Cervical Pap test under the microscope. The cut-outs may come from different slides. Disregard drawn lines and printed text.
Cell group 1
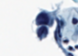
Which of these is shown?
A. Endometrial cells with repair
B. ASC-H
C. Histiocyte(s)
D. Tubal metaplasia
B. ASC-H
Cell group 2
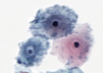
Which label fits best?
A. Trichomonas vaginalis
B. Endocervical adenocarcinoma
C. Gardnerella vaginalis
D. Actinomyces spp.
C. Gardnerella vaginalis